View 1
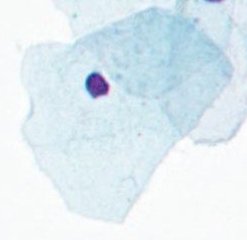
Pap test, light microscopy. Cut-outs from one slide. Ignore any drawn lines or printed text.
Read as superficial squamous cell(s).
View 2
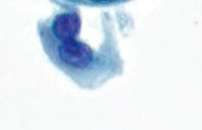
Endocervical glandular cell(s). Category: normal cellular component.
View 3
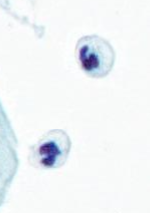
Interpretation: polymorphonuclear neutrophil(s).
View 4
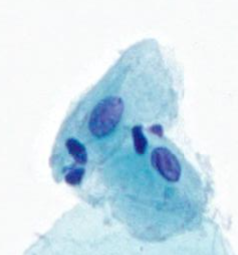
The finding here is intermediate squamous cell(s).
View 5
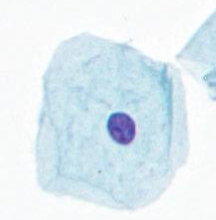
Intermediate squamous cell(s).
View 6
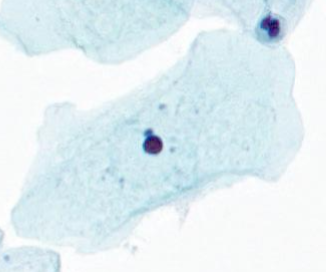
Seen here: superficial squamous cell(s) (category: normal cellular component).
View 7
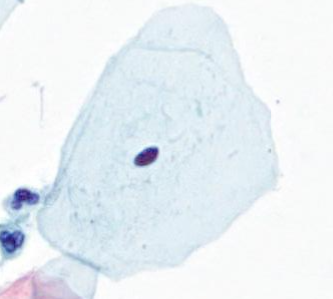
The finding here is superficial squamous cell(s).
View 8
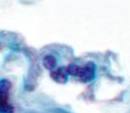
The finding here is polymorphonuclear neutrophil(s).